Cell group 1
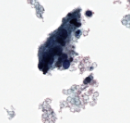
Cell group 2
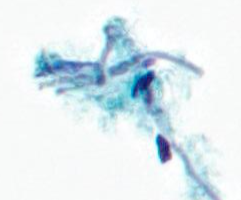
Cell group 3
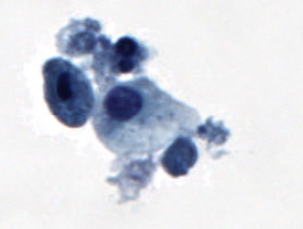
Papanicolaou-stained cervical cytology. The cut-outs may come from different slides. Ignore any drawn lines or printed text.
Cell group 1: HSIL
Cell group 2: fungal organisms morphologically consistent with Candida spp.
Cell group 3: parabasal cell(s)